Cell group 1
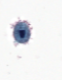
Papanicolaou-stained cervical cytology.
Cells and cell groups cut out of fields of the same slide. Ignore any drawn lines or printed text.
Finding: squamous metaplasia
Category: non-neoplastic finding
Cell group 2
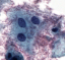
Finding: squamous metaplasia
Category: non-neoplastic finding
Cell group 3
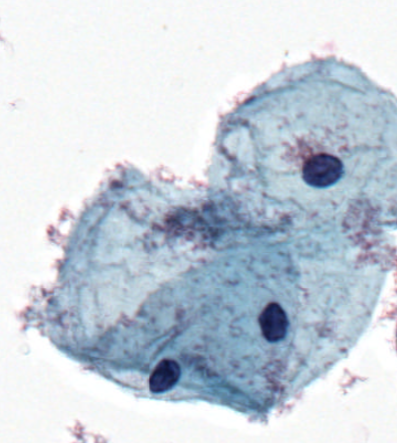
Finding: intermediate squamous cell(s)
Category: normal cellular component